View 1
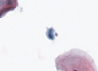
Gynecologic cytology (Pap test).
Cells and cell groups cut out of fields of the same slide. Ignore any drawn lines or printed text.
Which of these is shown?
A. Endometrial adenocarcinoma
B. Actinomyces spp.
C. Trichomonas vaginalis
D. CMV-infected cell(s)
C. Trichomonas vaginalis
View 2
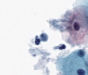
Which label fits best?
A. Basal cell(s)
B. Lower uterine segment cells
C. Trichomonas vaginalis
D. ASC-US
C. Trichomonas vaginalis
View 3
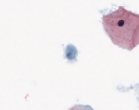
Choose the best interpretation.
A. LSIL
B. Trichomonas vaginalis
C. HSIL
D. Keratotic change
B. Trichomonas vaginalis